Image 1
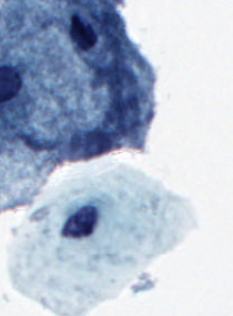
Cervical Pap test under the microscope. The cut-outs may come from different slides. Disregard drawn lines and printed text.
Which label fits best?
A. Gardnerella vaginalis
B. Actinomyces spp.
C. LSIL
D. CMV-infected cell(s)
A. Gardnerella vaginalis
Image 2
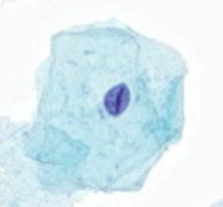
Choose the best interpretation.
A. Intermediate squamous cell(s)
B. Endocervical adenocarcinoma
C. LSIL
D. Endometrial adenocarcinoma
A. Intermediate squamous cell(s)
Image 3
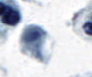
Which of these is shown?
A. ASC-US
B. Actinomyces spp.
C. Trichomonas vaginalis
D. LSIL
C. Trichomonas vaginalis